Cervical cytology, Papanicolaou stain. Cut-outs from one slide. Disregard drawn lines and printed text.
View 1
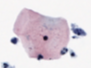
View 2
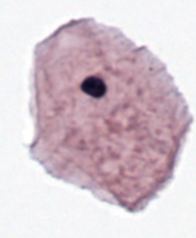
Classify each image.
View 1: superficial squamous cell(s)
View 2: superficial squamous cell(s)